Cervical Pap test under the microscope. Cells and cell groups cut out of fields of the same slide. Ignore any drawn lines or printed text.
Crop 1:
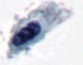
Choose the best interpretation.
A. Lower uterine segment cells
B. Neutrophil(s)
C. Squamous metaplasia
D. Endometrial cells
B. Neutrophil(s)
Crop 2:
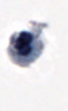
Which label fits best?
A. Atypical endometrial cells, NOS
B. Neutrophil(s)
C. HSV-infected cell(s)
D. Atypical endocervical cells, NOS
B. Neutrophil(s)
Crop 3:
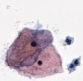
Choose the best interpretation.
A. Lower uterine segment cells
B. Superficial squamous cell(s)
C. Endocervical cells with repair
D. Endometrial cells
B. Superficial squamous cell(s)